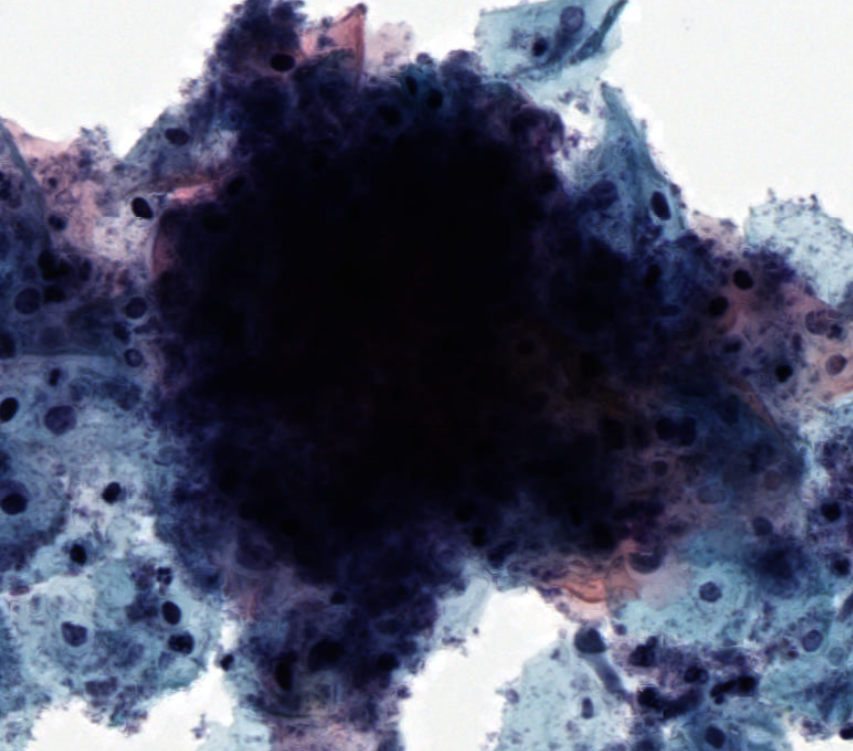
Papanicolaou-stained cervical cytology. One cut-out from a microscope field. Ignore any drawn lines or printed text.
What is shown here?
Seen here: Gardnerella vaginalis (shift in flora suggestive of bacterial vaginosis) (category: organism).